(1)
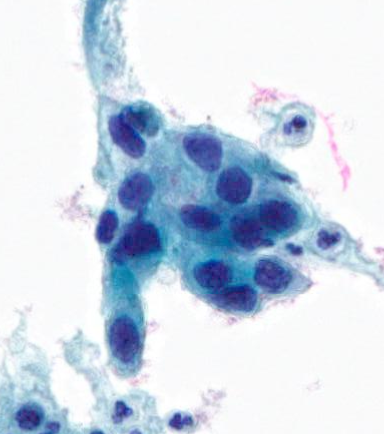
Papanicolaou-stained cervical cytology.
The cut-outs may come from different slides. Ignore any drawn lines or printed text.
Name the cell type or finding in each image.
Read as ASC-H.
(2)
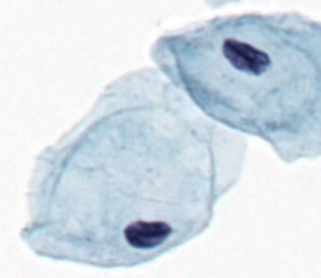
Intermediate squamous cell(s).
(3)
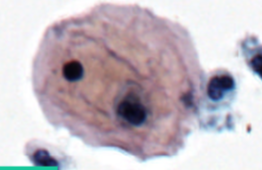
Seen here: superficial squamous cell(s) (category: normal cellular component).
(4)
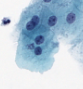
This shows intermediate squamous cell(s).
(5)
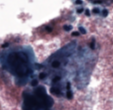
Gardnerella vaginalis (shift in flora suggestive of bacterial vaginosis). Category: organism.
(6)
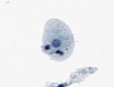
Squamous metaplasia. Category: non-neoplastic finding.